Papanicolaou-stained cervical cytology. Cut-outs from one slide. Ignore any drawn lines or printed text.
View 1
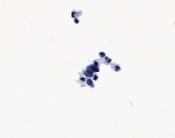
Finding: neutrophil(s)
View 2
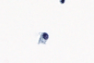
Finding: neutrophil(s)
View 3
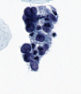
Finding: HSIL
Category: epithelial cell abnormality, squamous
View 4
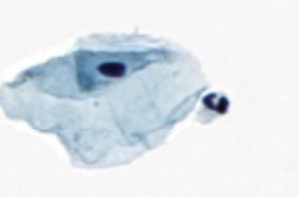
Finding: intermediate squamous cell(s)
Category: normal cellular component